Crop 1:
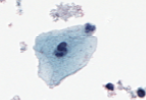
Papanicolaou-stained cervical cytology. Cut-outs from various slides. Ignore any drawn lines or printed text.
Intermediate squamous cell(s).
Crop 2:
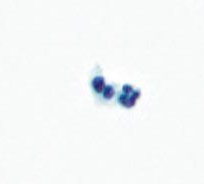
Interpretation: polymorphonuclear neutrophil(s).
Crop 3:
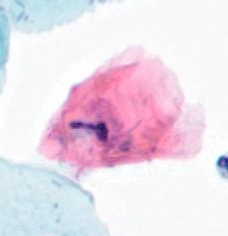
Superficial squamous cell(s).
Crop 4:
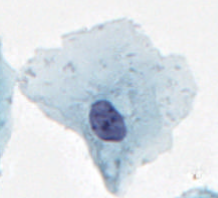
This shows intermediate squamous cell(s).
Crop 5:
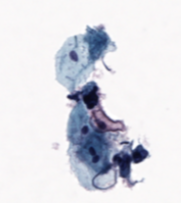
Seen here: intermediate squamous cell(s) (category: normal cellular component).
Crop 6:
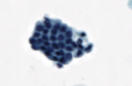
Endocervical glandular cell(s). Category: normal cellular component.
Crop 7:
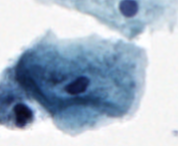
Intermediate squamous cell(s).
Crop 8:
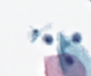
This shows Trichomonas vaginalis.